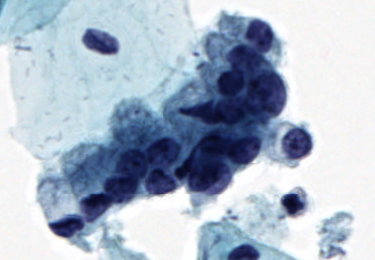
Papanicolaou-stained cervical cytology.
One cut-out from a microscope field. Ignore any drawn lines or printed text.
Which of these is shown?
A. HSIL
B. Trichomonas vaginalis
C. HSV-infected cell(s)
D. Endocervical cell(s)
D. Endocervical cell(s)